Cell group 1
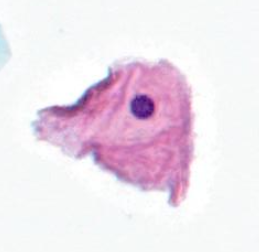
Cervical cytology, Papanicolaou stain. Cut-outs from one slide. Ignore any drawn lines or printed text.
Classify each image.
This shows superficial squamous cell(s).
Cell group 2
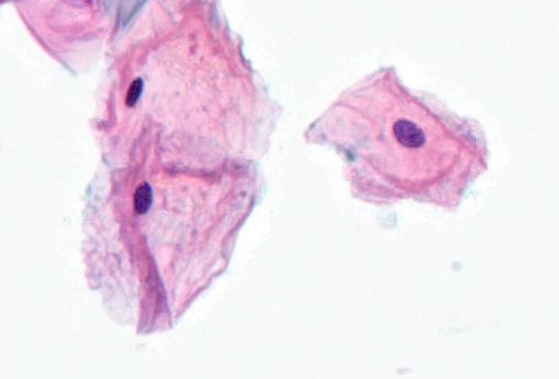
The finding here is superficial squamous cell(s).
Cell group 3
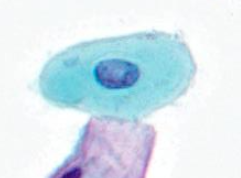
The finding here is squamous metaplasia.
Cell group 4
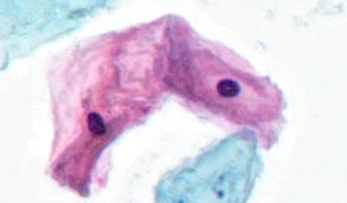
Seen here: superficial squamous cell(s) (category: normal cellular component).
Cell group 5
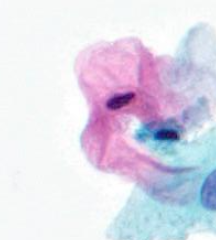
Superficial squamous cell(s).